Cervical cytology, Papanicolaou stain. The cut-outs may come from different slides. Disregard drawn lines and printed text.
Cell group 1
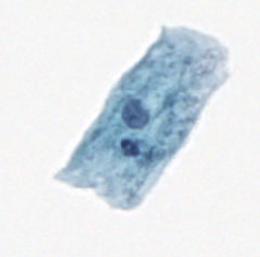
The finding here is intermediate squamous cell(s).
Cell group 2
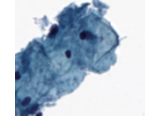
This shows superficial squamous cell(s).
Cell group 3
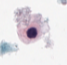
Superficial squamous cell(s).